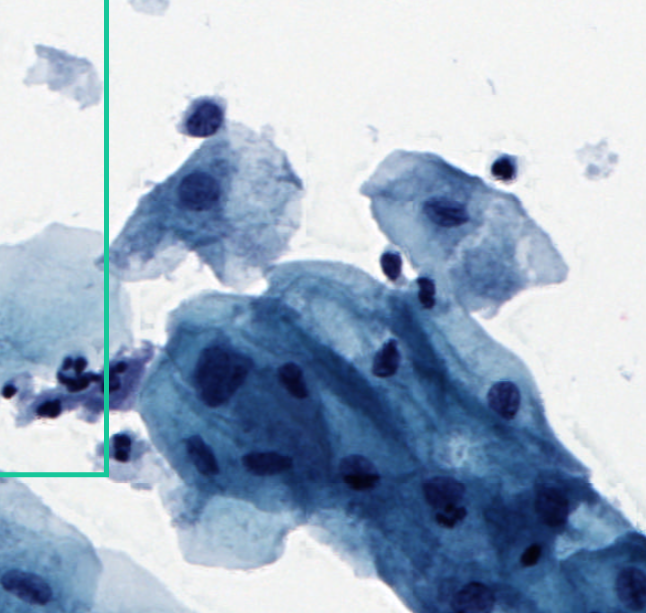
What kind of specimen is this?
Pap test, light microscopy.
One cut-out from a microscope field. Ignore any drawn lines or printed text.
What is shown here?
Seen here: intermediate squamous cell(s) (category: normal cellular component).